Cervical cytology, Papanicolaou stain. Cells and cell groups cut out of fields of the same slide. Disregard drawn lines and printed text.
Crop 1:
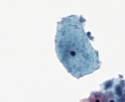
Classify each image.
Seen here: Gardnerella vaginalis (shift in flora suggestive of bacterial vaginosis) (category: organism).
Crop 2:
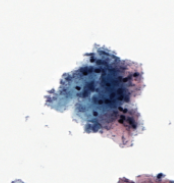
Seen here: Gardnerella vaginalis (shift in flora suggestive of bacterial vaginosis) (category: organism).
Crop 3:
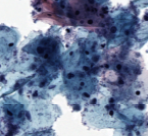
Gardnerella vaginalis (shift in flora suggestive of bacterial vaginosis).